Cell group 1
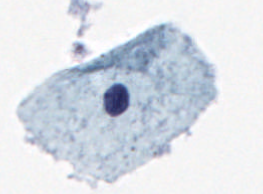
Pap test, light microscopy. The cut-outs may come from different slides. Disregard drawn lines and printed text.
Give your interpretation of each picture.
This shows intermediate squamous cell(s).
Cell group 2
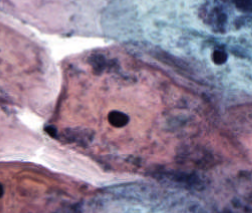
Superficial squamous cell(s).
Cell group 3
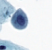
Parabasal cell(s).
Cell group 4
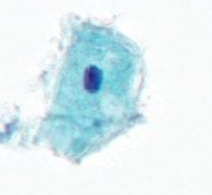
Seen here: Gardnerella vaginalis (category: organism).